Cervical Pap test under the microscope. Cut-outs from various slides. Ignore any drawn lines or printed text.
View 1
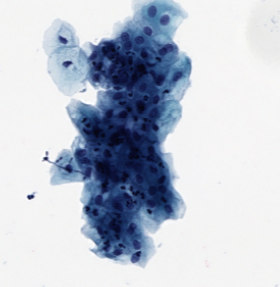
Finding: fungal organisms morphologically consistent with Candida spp.
Category: organism
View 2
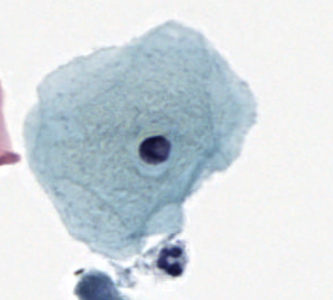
Finding: superficial squamous cell(s)
Category: normal cellular component
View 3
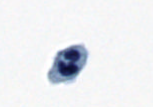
Finding: polymorphonuclear neutrophil(s)
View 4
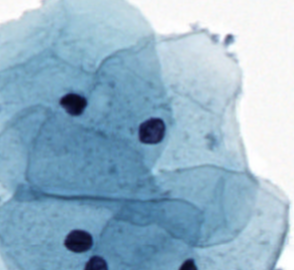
Finding: superficial squamous cell(s)
Category: normal cellular component
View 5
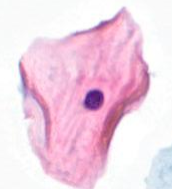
Finding: superficial squamous cell(s)
Category: normal cellular component
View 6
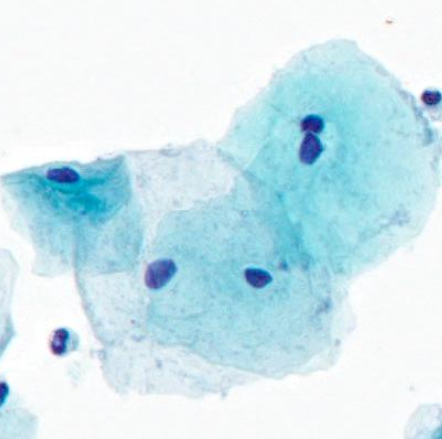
Finding: intermediate squamous cell(s)
Category: normal cellular component